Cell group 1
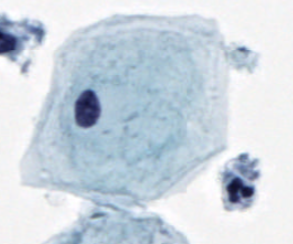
Cervical cytology, Papanicolaou stain.
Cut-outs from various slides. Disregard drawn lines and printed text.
Interpretation: intermediate squamous cell(s).
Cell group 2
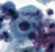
Read as atypical squamous cells, cannot exclude HSIL (ASC-H).
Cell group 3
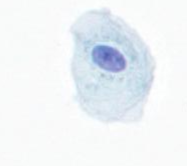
Interpretation: intermediate squamous cell(s).
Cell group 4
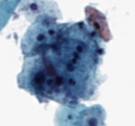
The finding here is Gardnerella vaginalis (shift in flora suggestive of bacterial vaginosis).